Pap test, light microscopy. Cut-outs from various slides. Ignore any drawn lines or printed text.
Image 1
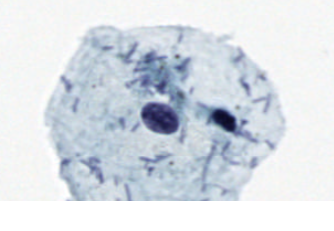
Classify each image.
This shows intermediate squamous cell(s).
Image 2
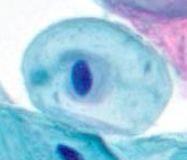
Interpretation: intermediate squamous cell(s).
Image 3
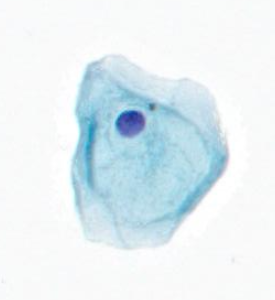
Intermediate squamous cell(s).
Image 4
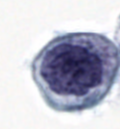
Read as HSIL.
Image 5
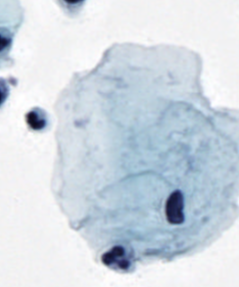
This shows superficial squamous cell(s).
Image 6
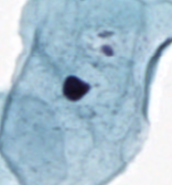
Read as superficial squamous cell(s).
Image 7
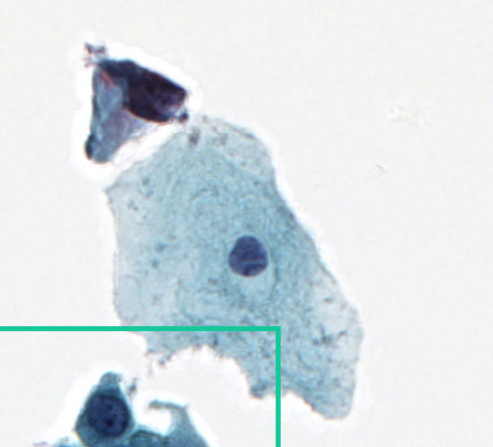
This shows intermediate squamous cell(s).
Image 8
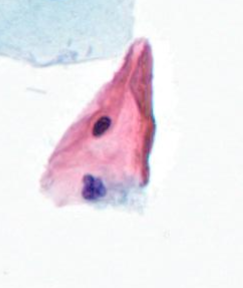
The finding here is superficial squamous cell(s).